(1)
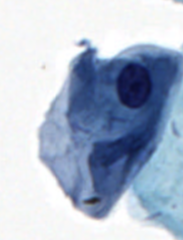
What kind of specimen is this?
Cervical cytology, Papanicolaou stain.
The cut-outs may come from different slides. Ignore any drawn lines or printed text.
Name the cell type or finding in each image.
The finding here is intermediate squamous cell(s).
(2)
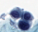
Seen here: high-grade squamous intraepithelial lesion (HSIL) (category: epithelial cell abnormality, squamous).
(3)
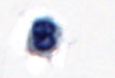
Interpretation: polymorphonuclear neutrophil(s).
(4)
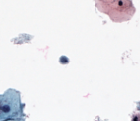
This shows Trichomonas vaginalis.
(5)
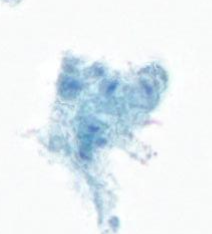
Seen here: Trichomonas vaginalis (category: organism).
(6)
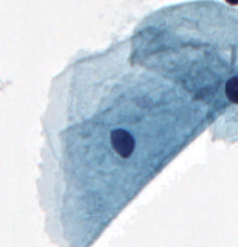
Superficial squamous cell(s).
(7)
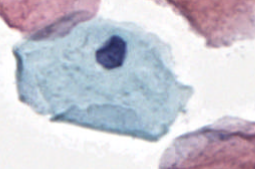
This shows intermediate squamous cell(s).
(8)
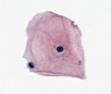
Seen here: superficial squamous cell(s) (category: normal cellular component).